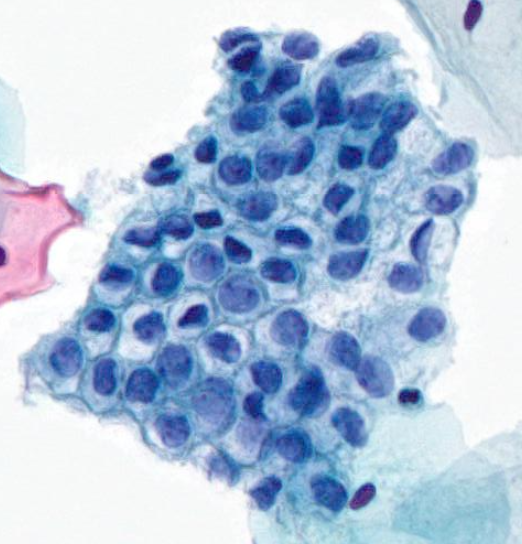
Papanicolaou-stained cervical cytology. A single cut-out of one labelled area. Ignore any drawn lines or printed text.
Endocervical glandular cell(s). Category: normal cellular component.